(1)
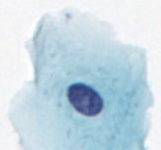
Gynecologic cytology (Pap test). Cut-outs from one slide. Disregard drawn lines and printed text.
Read as intermediate squamous cell(s).
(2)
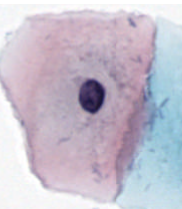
This shows intermediate squamous cell(s).
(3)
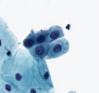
Interpretation: parabasal cell(s).
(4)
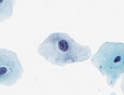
Read as squamous cell(s) with repair.
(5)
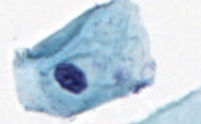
Seen here: intermediate squamous cell(s) (category: normal cellular component).
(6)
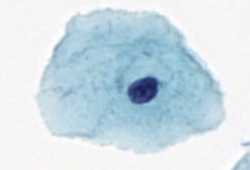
Read as intermediate squamous cell(s).